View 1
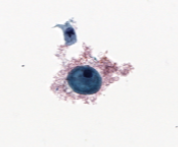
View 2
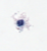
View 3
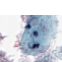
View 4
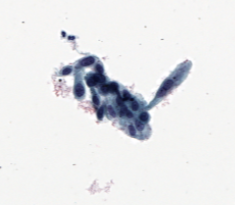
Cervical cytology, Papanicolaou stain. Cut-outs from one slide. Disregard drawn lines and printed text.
View 1: parabasal cell(s)
View 2: lymphocyte(s)
View 3: Gardnerella vaginalis
View 4: high-grade squamous intraepithelial lesion (HSIL)